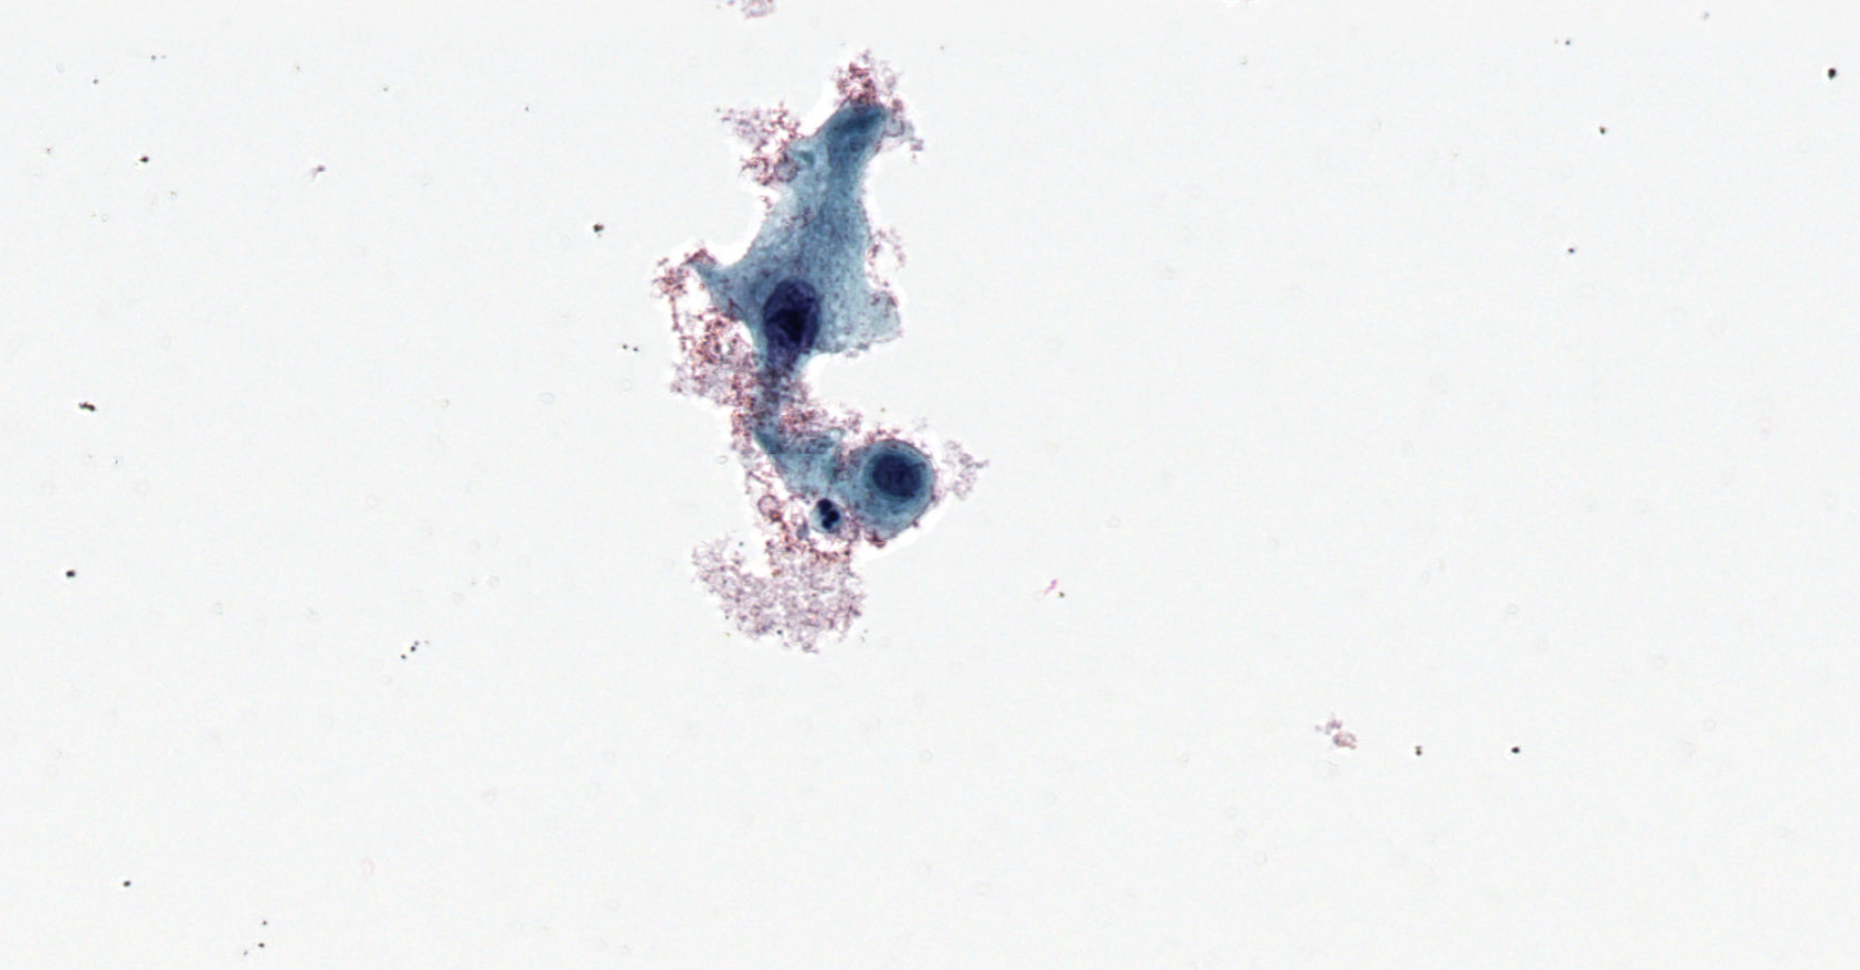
Papanicolaou-stained cervical cytology.
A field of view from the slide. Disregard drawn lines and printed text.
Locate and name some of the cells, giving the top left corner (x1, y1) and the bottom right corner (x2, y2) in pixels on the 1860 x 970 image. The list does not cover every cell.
- x1=570, y1=115, x2=1226, y2=654: atypical squamous cells of undetermined significance (ASC-US)